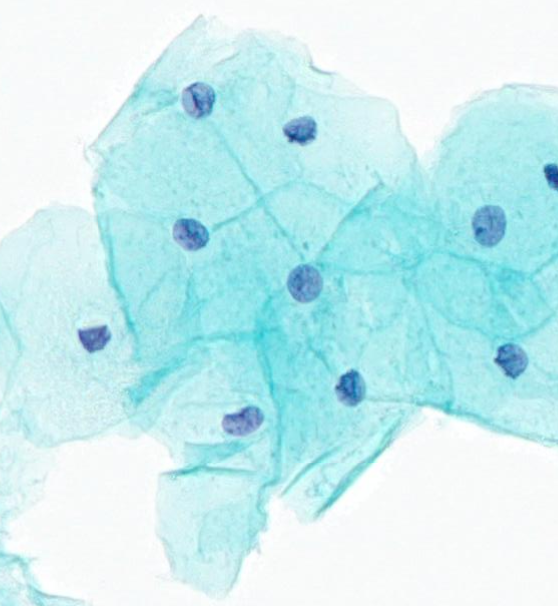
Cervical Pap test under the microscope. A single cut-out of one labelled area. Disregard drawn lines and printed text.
Intermediate squamous cell(s).